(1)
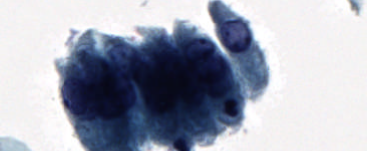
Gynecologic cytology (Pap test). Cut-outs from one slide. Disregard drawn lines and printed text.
Endocervical cell(s).
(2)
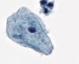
Intermediate squamous cell(s).
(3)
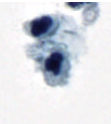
The finding here is polymorphonuclear neutrophil(s).
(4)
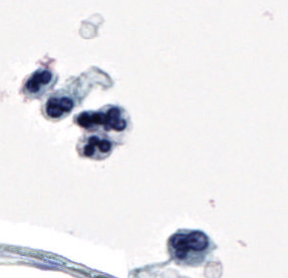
Polymorphonuclear neutrophil(s).
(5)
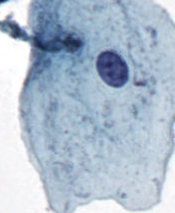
Seen here: intermediate squamous cell(s) (category: normal cellular component).
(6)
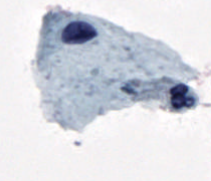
Interpretation: intermediate squamous cell(s).
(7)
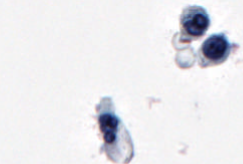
The finding here is polymorphonuclear neutrophil(s).
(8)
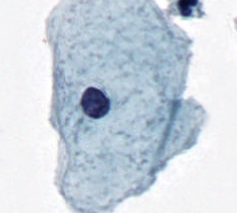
Intermediate squamous cell(s).